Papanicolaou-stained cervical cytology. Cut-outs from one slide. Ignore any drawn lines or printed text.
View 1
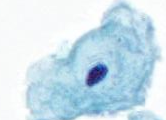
Seen here: superficial squamous cell(s) (category: normal cellular component).
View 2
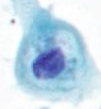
LSIL. Category: epithelial cell abnormality, squamous.
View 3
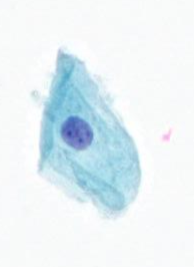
The finding here is intermediate squamous cell(s).
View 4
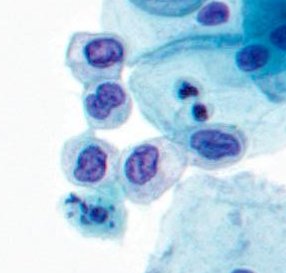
Seen here: ASC-H (category: epithelial cell abnormality, squamous).
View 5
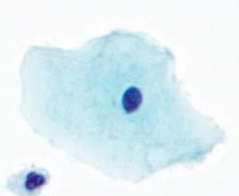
Superficial squamous cell(s). Category: normal cellular component.